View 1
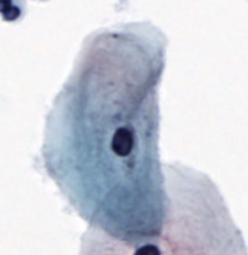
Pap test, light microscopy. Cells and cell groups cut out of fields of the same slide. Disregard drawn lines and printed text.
Finding: superficial squamous cell(s)
Category: normal cellular component
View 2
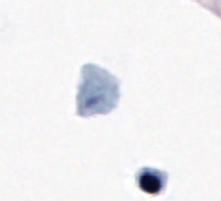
Finding: Trichomonas vaginalis
Category: organism
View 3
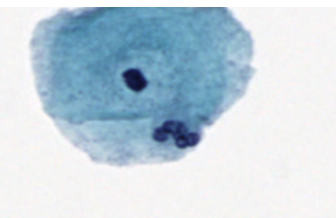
Finding: superficial squamous cell(s)
Category: normal cellular component